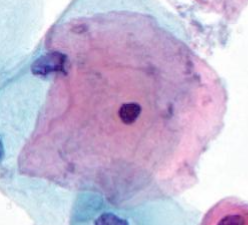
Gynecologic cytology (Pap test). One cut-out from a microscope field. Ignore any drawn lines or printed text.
Interpretation: superficial squamous cell(s).